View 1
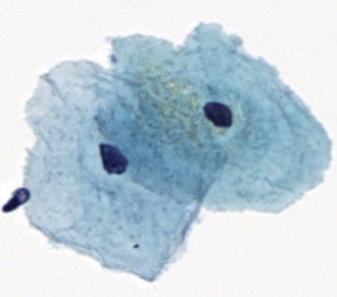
Papanicolaou-stained cervical cytology.
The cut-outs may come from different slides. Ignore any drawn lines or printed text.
This shows intermediate squamous cell(s).
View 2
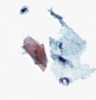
Seen here: keratotic change (category: non-neoplastic finding).
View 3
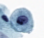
The finding here is squamous metaplasia.
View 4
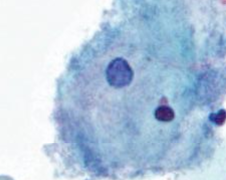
Seen here: Gardnerella vaginalis (category: organism).
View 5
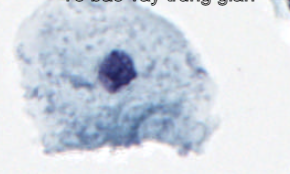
This shows intermediate squamous cell(s).
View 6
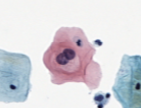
Seen here: ASC-US (category: epithelial cell abnormality, squamous).